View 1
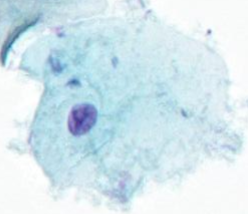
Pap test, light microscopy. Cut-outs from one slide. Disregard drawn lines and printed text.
Intermediate squamous cell(s). Category: normal cellular component.
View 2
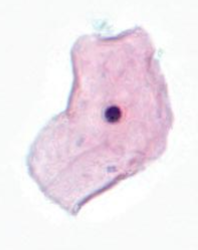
The finding here is superficial squamous cell(s).
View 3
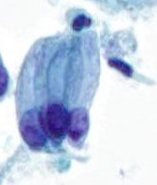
The finding here is endocervical cell(s).
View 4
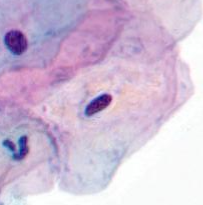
The finding here is superficial squamous cell(s).